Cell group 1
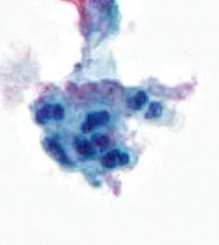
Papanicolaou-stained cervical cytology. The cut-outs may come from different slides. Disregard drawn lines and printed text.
Finding: polymorphonuclear neutrophil(s)
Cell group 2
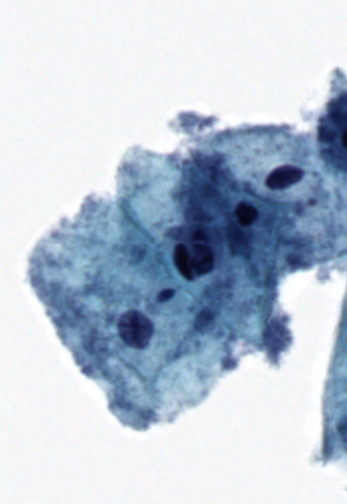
Finding: shift in flora suggestive of bacterial vaginosis
Category: organism
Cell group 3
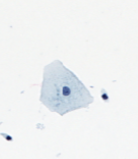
Finding: intermediate squamous cell(s)
Category: normal cellular component
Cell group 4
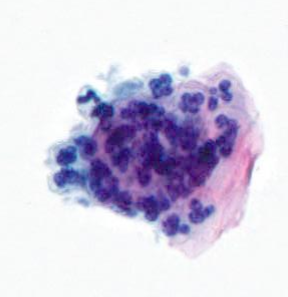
Finding: polymorphonuclear neutrophil(s)
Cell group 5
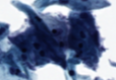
Finding: shift in flora suggestive of bacterial vaginosis
Category: organism